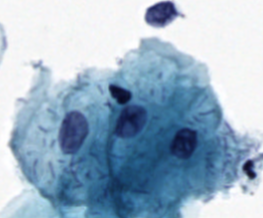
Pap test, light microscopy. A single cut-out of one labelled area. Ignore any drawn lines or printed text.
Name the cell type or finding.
Parabasal cell(s). Category: normal cellular component.